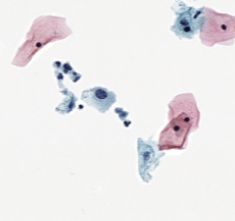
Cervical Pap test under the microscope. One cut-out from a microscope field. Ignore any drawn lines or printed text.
Finding: squamous cell(s) with repair
Category: non-neoplastic finding